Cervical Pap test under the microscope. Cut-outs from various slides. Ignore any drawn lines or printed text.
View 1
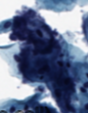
Finding: Gardnerella vaginalis (shift in flora suggestive of bacterial vaginosis)
Category: organism
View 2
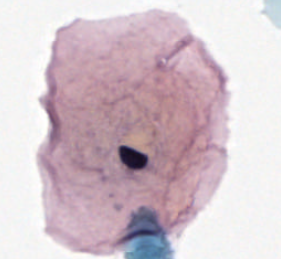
Finding: superficial squamous cell(s)
Category: normal cellular component
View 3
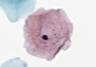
Finding: superficial squamous cell(s)
Category: normal cellular component
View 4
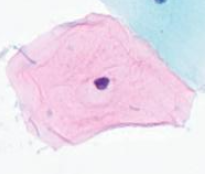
Finding: superficial squamous cell(s)
Category: normal cellular component
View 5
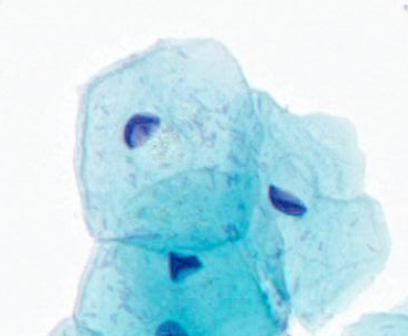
Finding: superficial squamous cell(s)
Category: normal cellular component
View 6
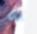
Finding: Trichomonas vaginalis
Category: organism
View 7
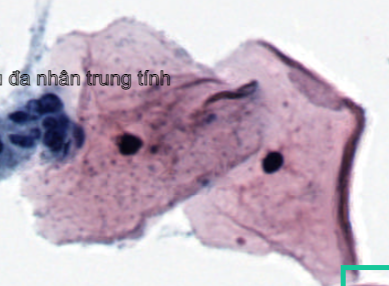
Finding: superficial squamous cell(s)
Category: normal cellular component
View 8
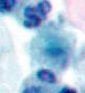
Finding: Trichomonas vaginalis
Category: organism